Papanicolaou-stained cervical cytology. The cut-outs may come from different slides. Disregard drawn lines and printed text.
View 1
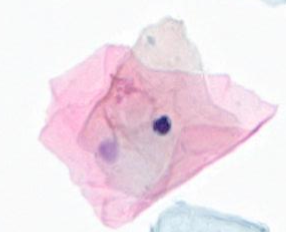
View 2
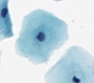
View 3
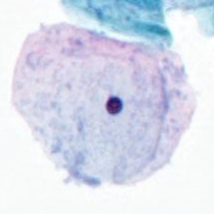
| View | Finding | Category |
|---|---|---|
| 1 | superficial squamous cell(s) | normal cellular component |
| 2 | intermediate squamous cell(s) | normal cellular component |
| 3 | superficial squamous cell(s) | normal cellular component |